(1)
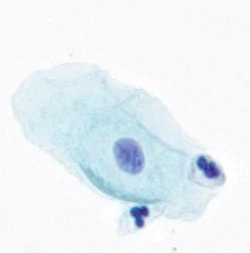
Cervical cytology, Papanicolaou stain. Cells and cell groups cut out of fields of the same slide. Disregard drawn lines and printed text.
The finding here is intermediate squamous cell(s).
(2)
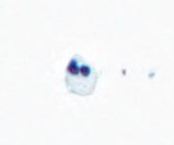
The finding here is neutrophil(s).
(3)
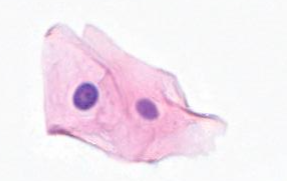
Seen here: superficial squamous cell(s) (category: normal cellular component).
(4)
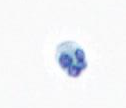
The finding here is neutrophil(s).